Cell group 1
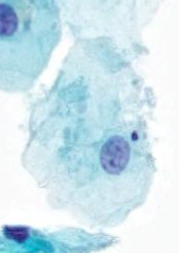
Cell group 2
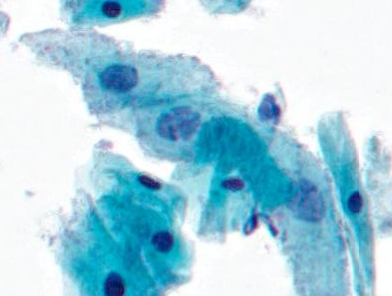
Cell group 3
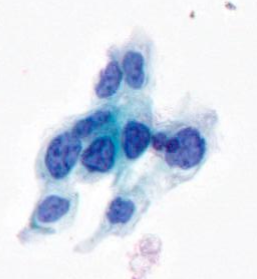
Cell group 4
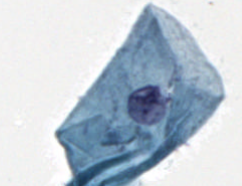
Cervical Pap test under the microscope.
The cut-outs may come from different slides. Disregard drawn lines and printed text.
Cell group 1: intermediate squamous cell(s)
Cell group 2: atypical squamous cells of undetermined significance (ASC-US)
Cell group 3: high-grade squamous intraepithelial lesion (HSIL)
Cell group 4: intermediate squamous cell(s)